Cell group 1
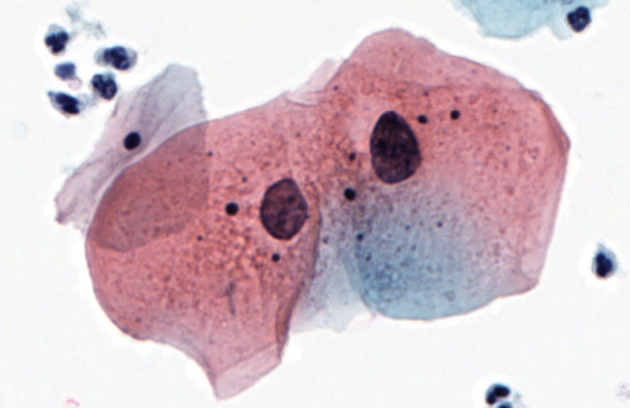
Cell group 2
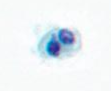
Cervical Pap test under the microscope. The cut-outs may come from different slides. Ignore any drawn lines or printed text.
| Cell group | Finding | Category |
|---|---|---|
| 1 | LSIL | epithelial cell abnormality, squamous |
| 2 | polymorphonuclear neutrophil(s) | - |